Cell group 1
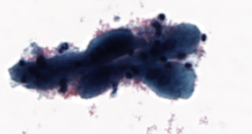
Cervical Pap test under the microscope.
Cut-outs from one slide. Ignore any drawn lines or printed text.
The finding here is cellular changes consistent with herpes simplex virus.
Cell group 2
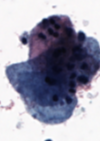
Gardnerella vaginalis.